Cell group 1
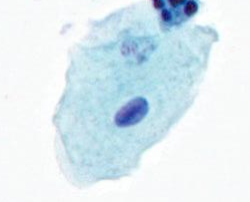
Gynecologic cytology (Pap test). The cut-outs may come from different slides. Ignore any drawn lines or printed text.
Interpretation: intermediate squamous cell(s).
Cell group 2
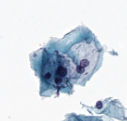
The finding here is LSIL.
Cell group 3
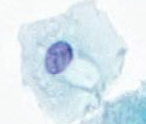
Seen here: intermediate squamous cell(s) (category: normal cellular component).